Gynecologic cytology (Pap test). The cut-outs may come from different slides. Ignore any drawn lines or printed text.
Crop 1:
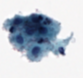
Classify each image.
Parabasal cell(s).
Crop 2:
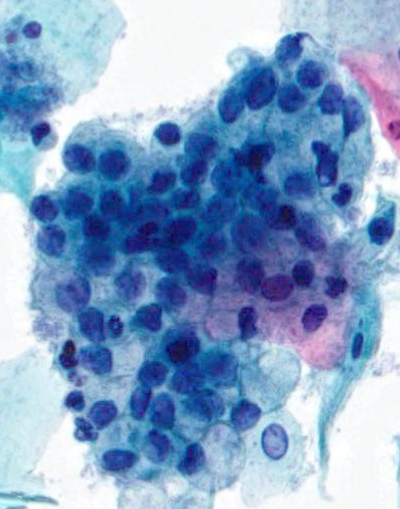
The finding here is endocervical cell(s).
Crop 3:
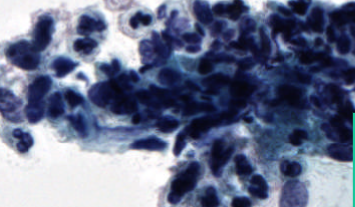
Read as polymorphonuclear neutrophil(s).
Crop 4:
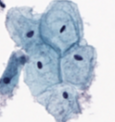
Read as superficial squamous cell(s).
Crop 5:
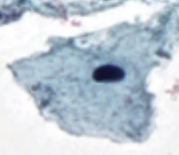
Superficial squamous cell(s). Category: normal cellular component.